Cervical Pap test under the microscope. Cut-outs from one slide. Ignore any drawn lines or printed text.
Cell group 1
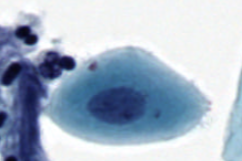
Read as squamous metaplasia.
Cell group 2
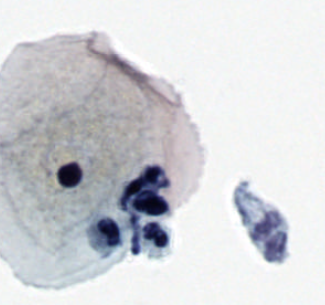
Seen here: superficial squamous cell(s) (category: normal cellular component).
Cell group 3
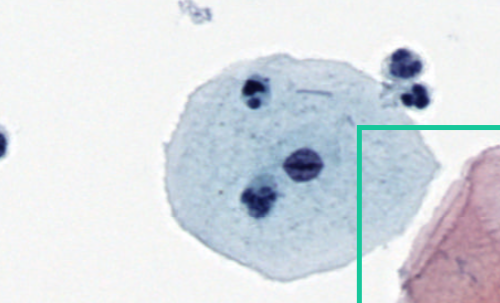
Seen here: intermediate squamous cell(s) (category: normal cellular component).
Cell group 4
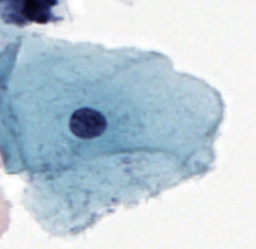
Intermediate squamous cell(s).